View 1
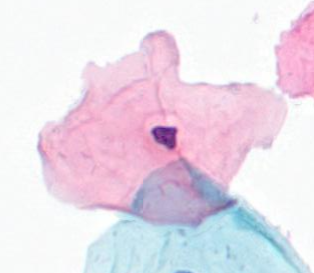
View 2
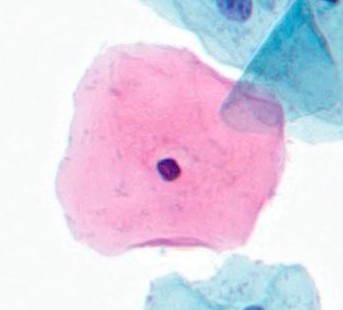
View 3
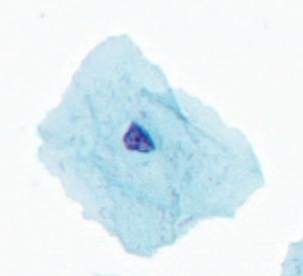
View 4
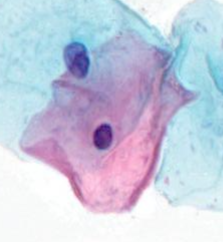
Cervical Pap test under the microscope.
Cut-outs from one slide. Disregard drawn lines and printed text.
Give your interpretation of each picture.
View 1: superficial squamous cell(s)
View 2: superficial squamous cell(s)
View 3: intermediate squamous cell(s)
View 4: superficial squamous cell(s)